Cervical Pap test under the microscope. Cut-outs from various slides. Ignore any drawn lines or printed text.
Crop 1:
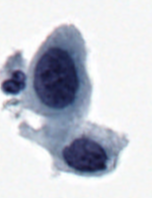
Seen here: high-grade squamous intraepithelial lesion (HSIL) (category: epithelial cell abnormality, squamous).
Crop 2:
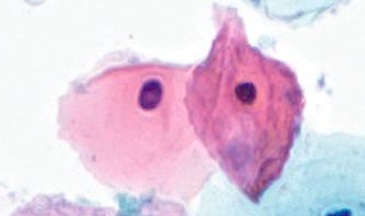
This shows superficial squamous cell(s).
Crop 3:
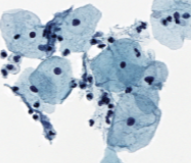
Interpretation: intermediate squamous cell(s).